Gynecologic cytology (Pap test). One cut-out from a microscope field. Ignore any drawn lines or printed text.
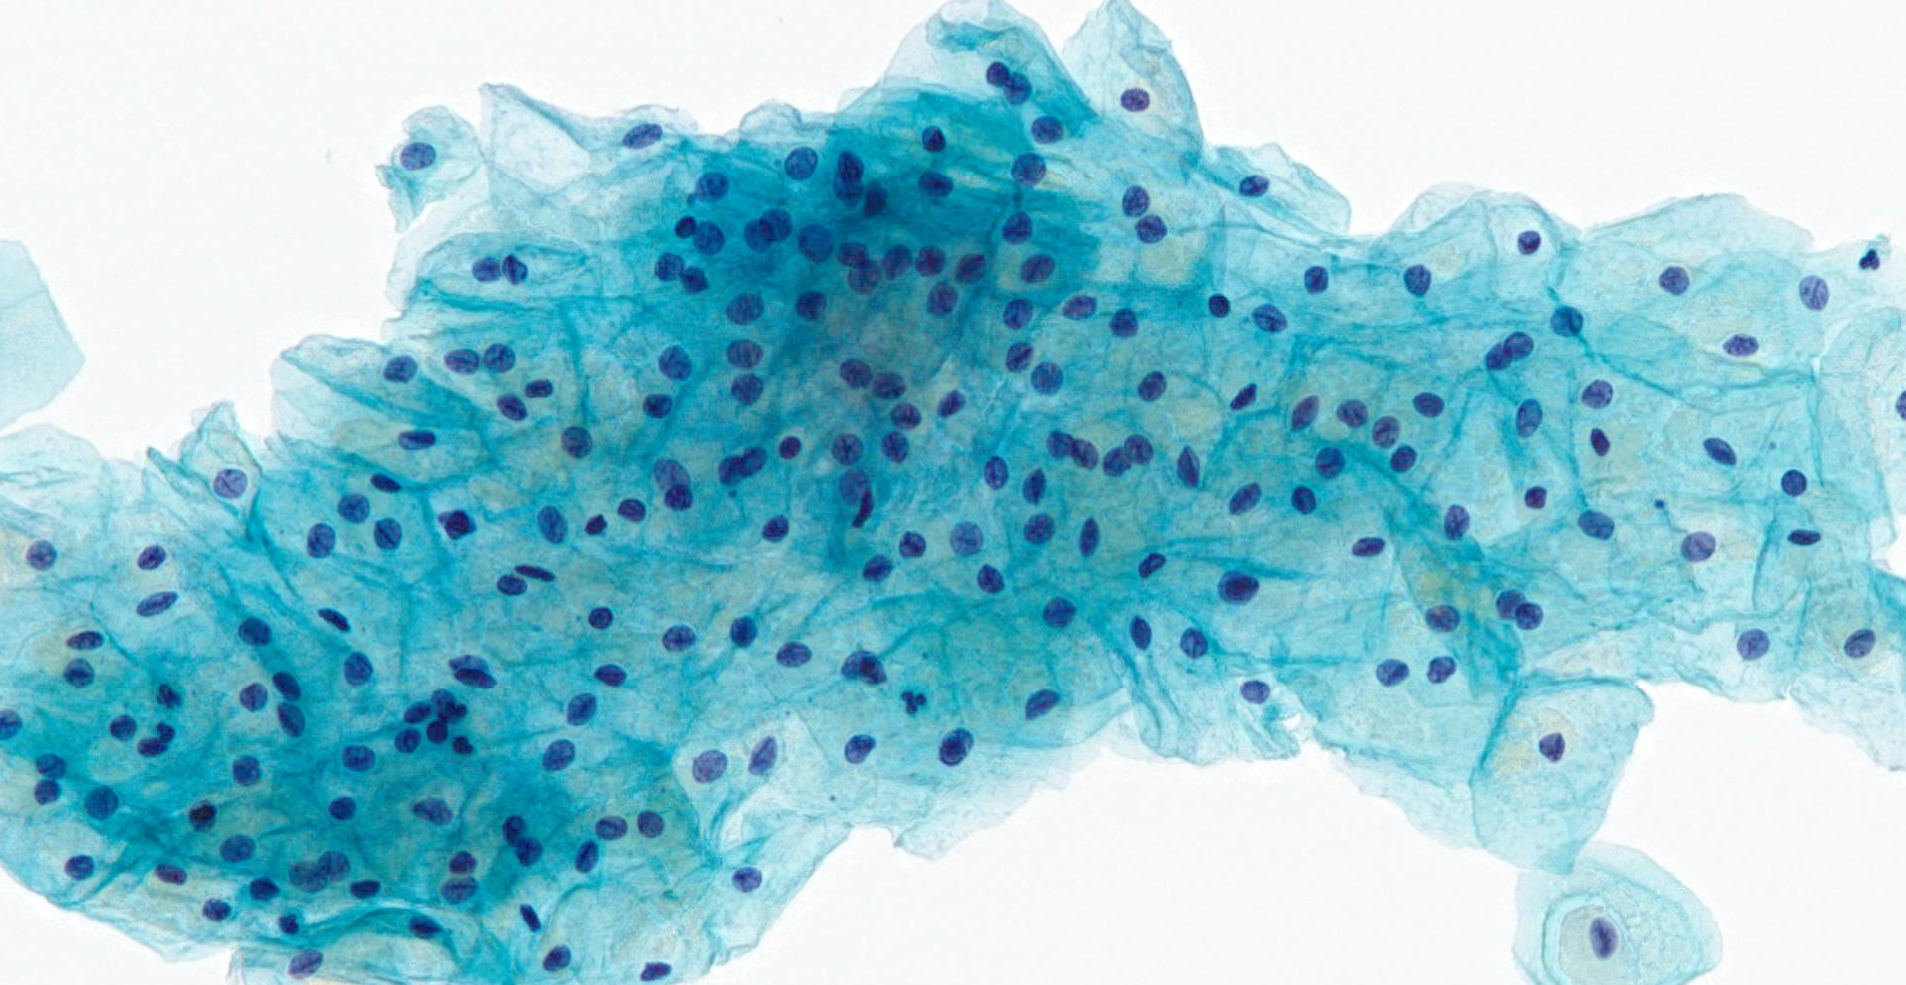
{"finding": "intermediate squamous cell(s)", "category": "normal cellular component"}